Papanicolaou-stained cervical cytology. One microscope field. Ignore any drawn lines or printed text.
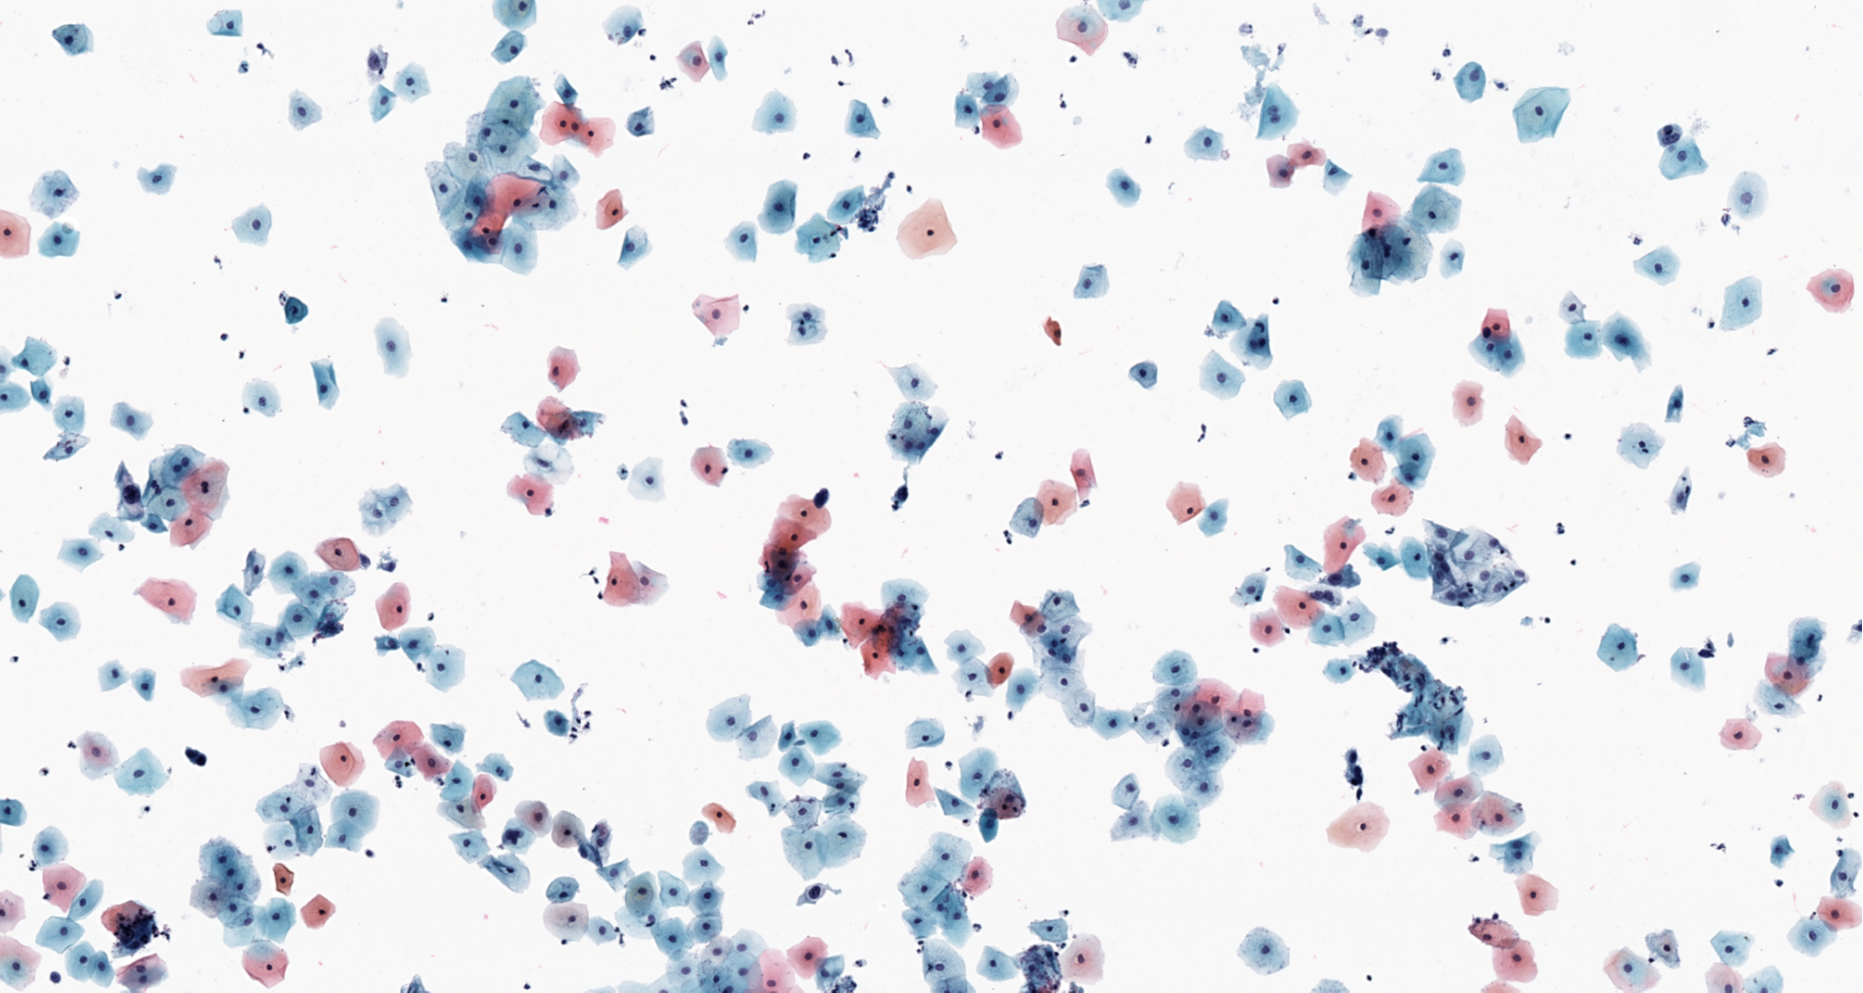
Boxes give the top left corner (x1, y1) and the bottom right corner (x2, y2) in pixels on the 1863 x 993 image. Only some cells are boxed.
High-grade squamous intraepithelial lesion (HSIL) at x1=777, y1=870, x2=850, y2=931
High-grade squamous intraepithelial lesion (HSIL) at x1=1304, y1=556, x2=1372, y2=612
ASC-US at x1=1411, y1=510, x2=1546, y2=619